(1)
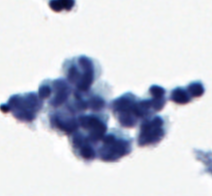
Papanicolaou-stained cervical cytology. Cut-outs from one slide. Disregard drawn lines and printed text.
Polymorphonuclear neutrophil(s).
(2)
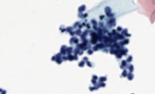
This shows polymorphonuclear neutrophil(s).